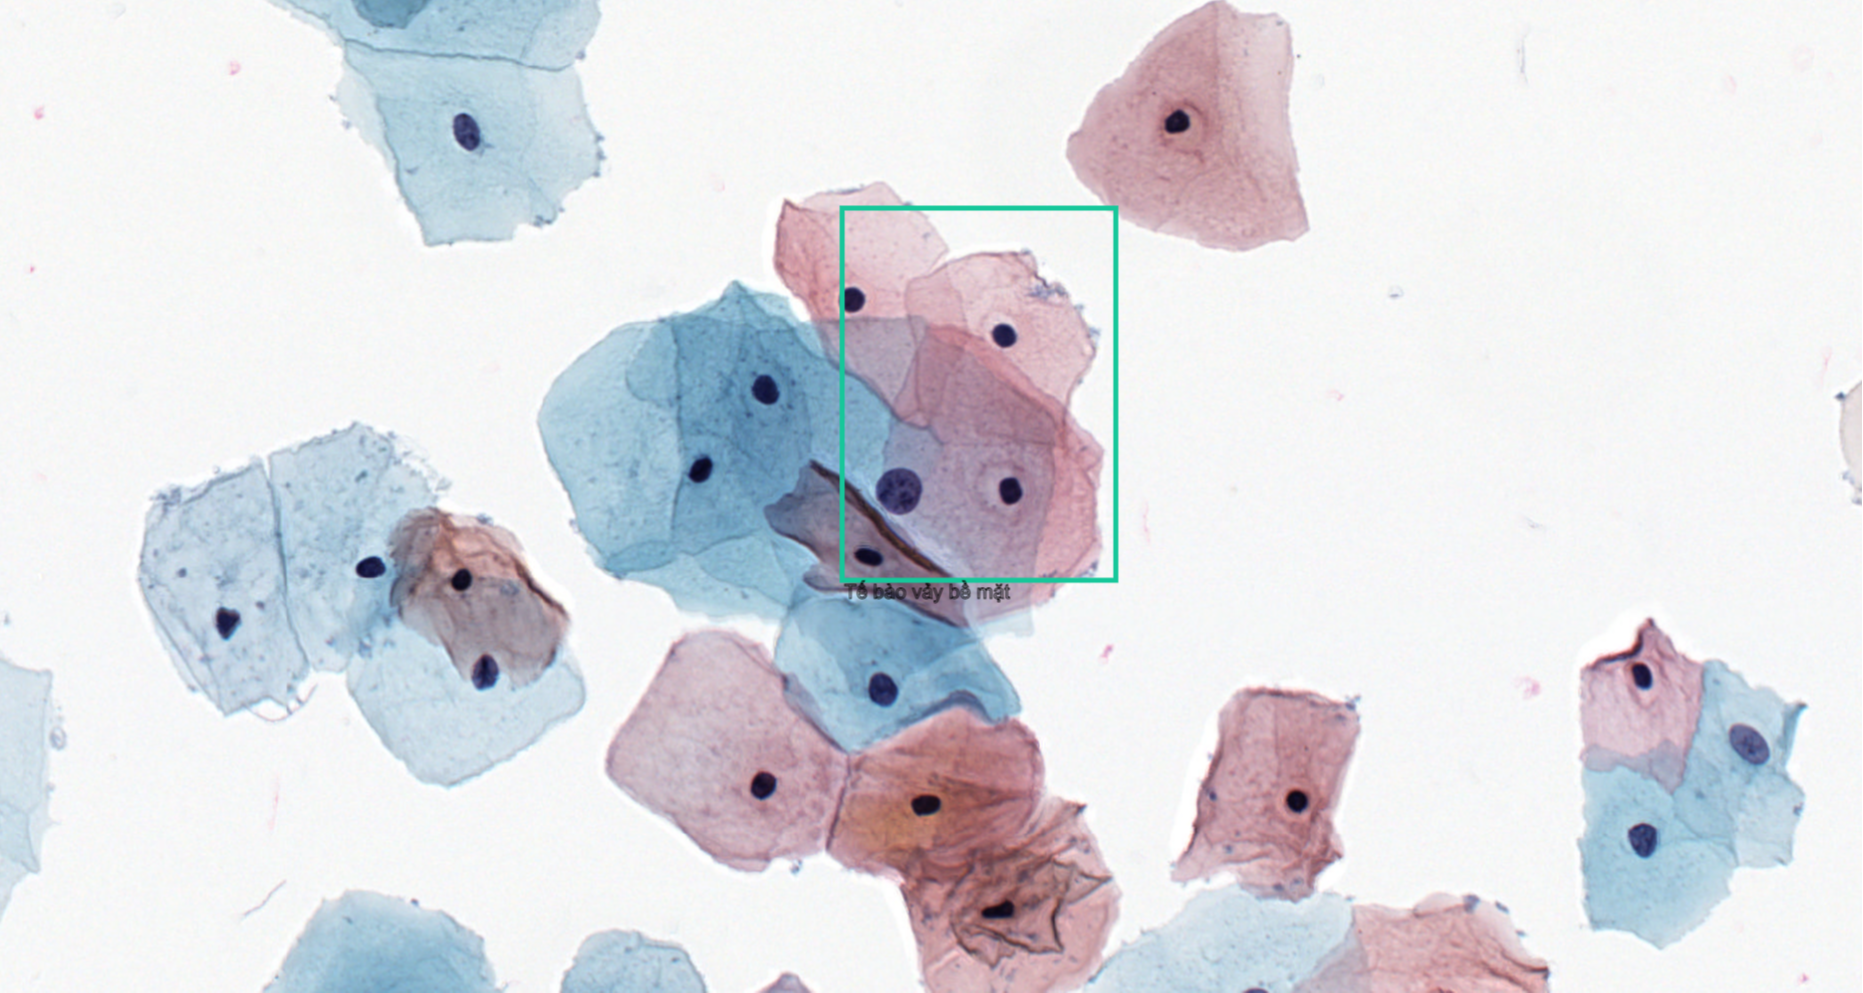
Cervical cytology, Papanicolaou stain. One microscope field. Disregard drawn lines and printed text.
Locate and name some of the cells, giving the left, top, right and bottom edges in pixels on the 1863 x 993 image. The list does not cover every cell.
- left=74, top=456, right=330, bottom=734: superficial squamous cell(s)
- left=315, top=18, right=654, bottom=257: intermediate squamous cell(s)
- left=532, top=307, right=814, bottom=572: superficial squamous cell(s)
- left=608, top=603, right=860, bottom=894: superficial squamous cell(s)
- left=1048, top=0, right=1370, bottom=287: superficial squamous cell(s)
- left=1132, top=644, right=1377, bottom=914: superficial squamous cell(s)
- left=1543, top=572, right=1749, bottom=822: superficial squamous cell(s)
- left=1563, top=714, right=1762, bottom=942: intermediate squamous cell(s)